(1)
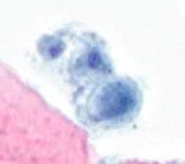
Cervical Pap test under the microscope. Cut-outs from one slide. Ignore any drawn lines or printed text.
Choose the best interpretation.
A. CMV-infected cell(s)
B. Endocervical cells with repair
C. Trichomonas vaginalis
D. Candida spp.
C. Trichomonas vaginalis
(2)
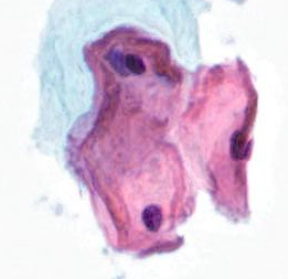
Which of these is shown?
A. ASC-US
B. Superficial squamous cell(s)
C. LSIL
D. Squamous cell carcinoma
B. Superficial squamous cell(s)
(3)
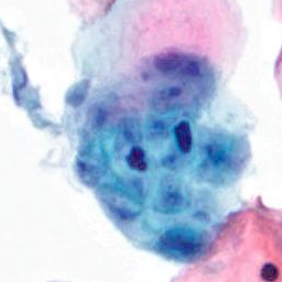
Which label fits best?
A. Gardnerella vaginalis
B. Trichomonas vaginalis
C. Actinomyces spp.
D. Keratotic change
B. Trichomonas vaginalis